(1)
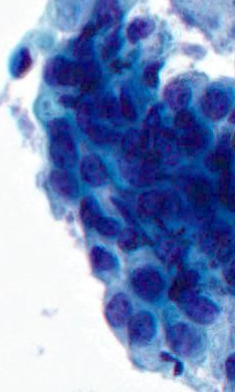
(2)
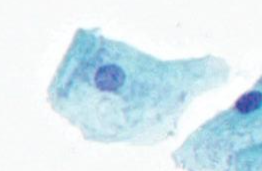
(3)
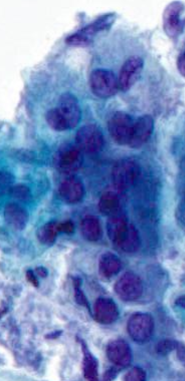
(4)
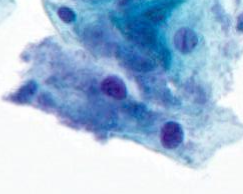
Cervical Pap test under the microscope.
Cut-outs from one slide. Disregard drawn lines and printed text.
Image 1: endocervical cell(s)
Image 2: intermediate squamous cell(s)
Image 3: endocervical cell(s)
Image 4: Gardnerella vaginalis (shift in flora suggestive of bacterial vaginosis)